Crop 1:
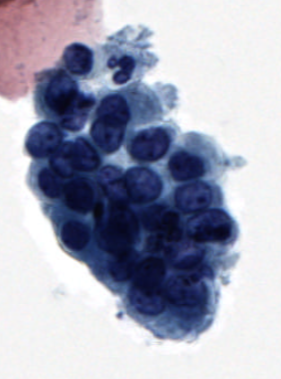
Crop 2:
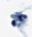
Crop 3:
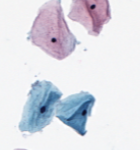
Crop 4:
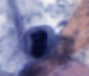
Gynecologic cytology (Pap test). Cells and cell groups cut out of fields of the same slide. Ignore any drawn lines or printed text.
Crop 1: endocervical cell(s)
Crop 2: neutrophil(s)
Crop 3: superficial squamous cell(s)
Crop 4: neutrophil(s)